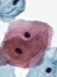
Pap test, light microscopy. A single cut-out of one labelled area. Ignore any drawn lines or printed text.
Interpretation: superficial squamous cell(s).